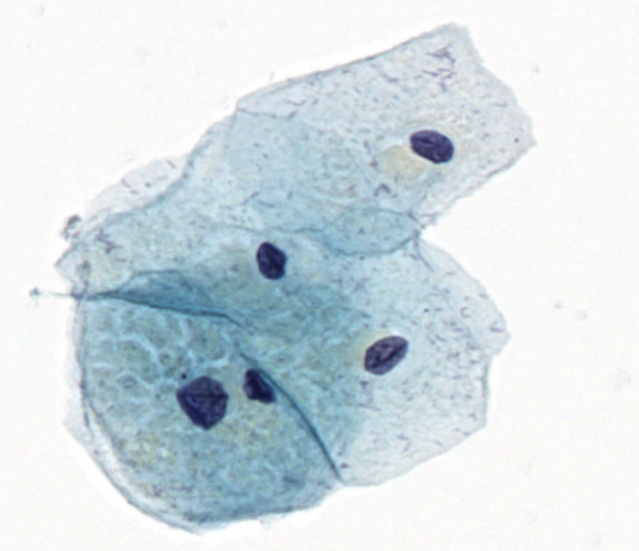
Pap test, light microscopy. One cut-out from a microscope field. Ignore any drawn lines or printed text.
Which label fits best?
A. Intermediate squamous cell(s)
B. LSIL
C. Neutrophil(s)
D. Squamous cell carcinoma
A. Intermediate squamous cell(s)